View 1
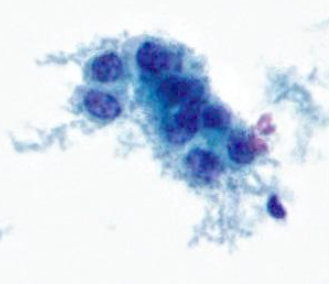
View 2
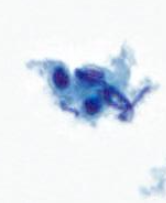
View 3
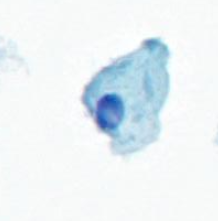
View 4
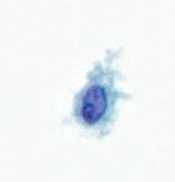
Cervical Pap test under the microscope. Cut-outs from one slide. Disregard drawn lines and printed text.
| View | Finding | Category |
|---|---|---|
| 1 | parabasal cell(s) | normal cellular component |
| 2 | parabasal cell(s) | normal cellular component |
| 3 | parabasal cell(s) | normal cellular component |
| 4 | parabasal cell(s) | normal cellular component |